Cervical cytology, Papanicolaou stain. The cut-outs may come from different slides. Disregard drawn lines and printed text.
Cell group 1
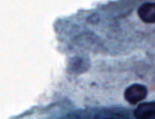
{"finding": "Trichomonas vaginalis", "category": "organism"}
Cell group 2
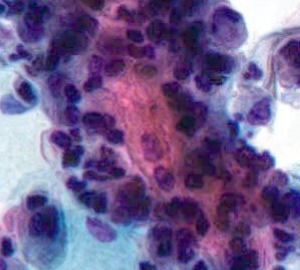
{"finding": "squamous cell carcinoma", "category": "epithelial cell abnormality, squamous"}
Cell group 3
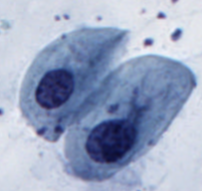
{"finding": "ASC-US", "category": "epithelial cell abnormality, squamous"}
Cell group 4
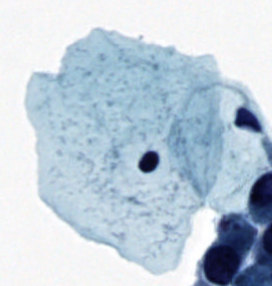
{"finding": "superficial squamous cell(s)", "category": "normal cellular component"}